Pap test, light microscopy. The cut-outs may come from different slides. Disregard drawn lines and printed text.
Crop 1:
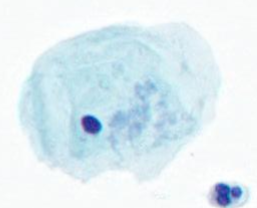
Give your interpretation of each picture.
Read as superficial squamous cell(s).
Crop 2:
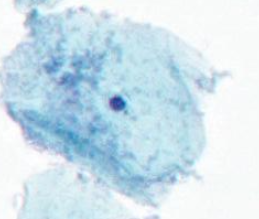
This shows Gardnerella vaginalis (shift in flora suggestive of bacterial vaginosis).
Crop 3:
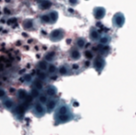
Parabasal cell(s).
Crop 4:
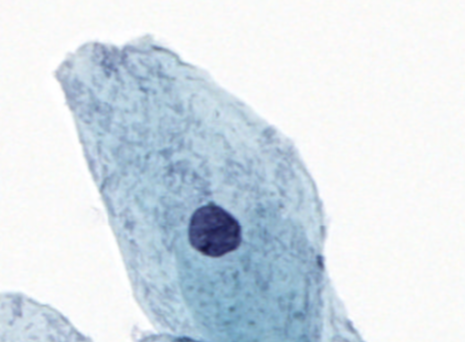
Gardnerella vaginalis (shift in flora suggestive of bacterial vaginosis).
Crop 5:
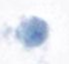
Interpretation: Trichomonas vaginalis.
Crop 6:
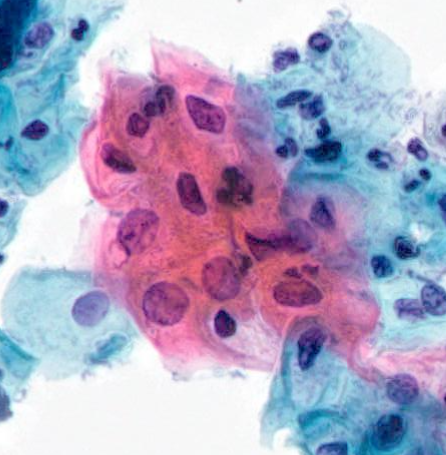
Read as LSIL.
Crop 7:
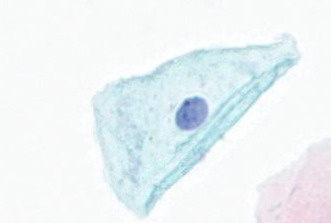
Interpretation: intermediate squamous cell(s).
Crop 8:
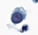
Read as ASC-H.